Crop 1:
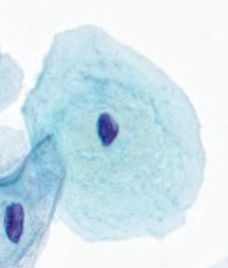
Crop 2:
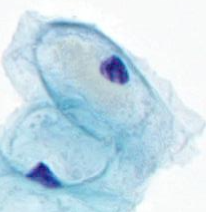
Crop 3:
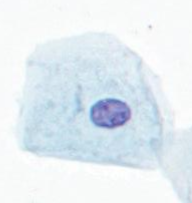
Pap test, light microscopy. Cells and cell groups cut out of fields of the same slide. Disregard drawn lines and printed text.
Crop 1: intermediate squamous cell(s)
Crop 2: superficial squamous cell(s)
Crop 3: intermediate squamous cell(s)